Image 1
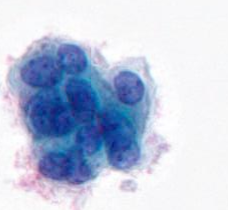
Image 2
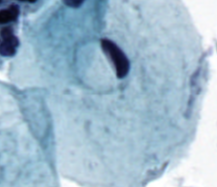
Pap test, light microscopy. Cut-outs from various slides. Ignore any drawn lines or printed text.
Image 1: HSIL
Image 2: superficial squamous cell(s)